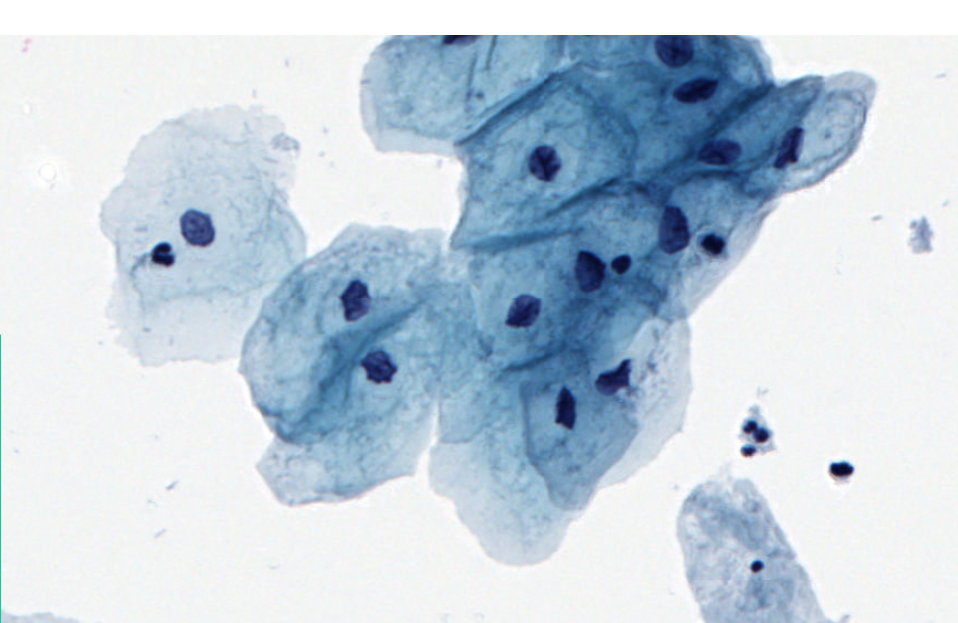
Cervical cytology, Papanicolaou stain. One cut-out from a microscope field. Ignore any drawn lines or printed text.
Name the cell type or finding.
Intermediate squamous cell(s). Category: normal cellular component.